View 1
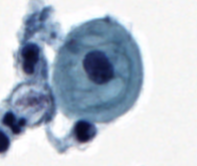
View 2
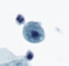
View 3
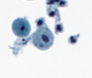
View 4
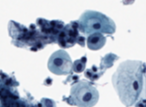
Cervical Pap test under the microscope.
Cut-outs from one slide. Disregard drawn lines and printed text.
View 1: squamous metaplasia
View 2: squamous metaplasia
View 3: squamous metaplasia
View 4: squamous metaplasia